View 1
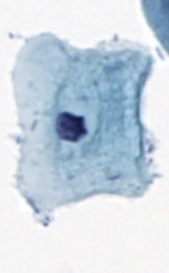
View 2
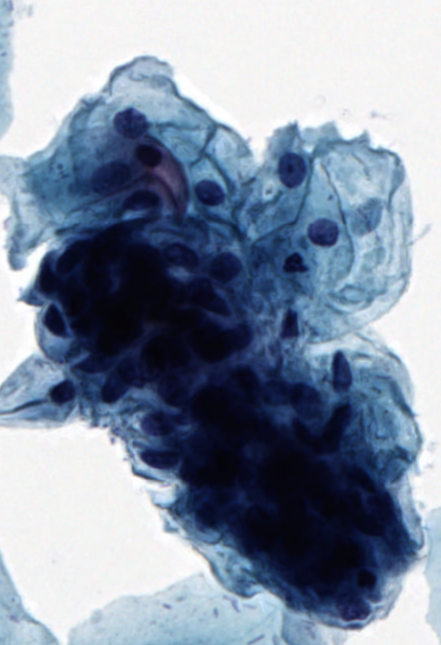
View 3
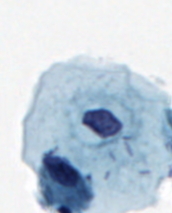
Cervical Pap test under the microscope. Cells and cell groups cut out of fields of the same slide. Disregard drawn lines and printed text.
View 1: intermediate squamous cell(s)
View 2: squamous cell(s) with repair
View 3: intermediate squamous cell(s)